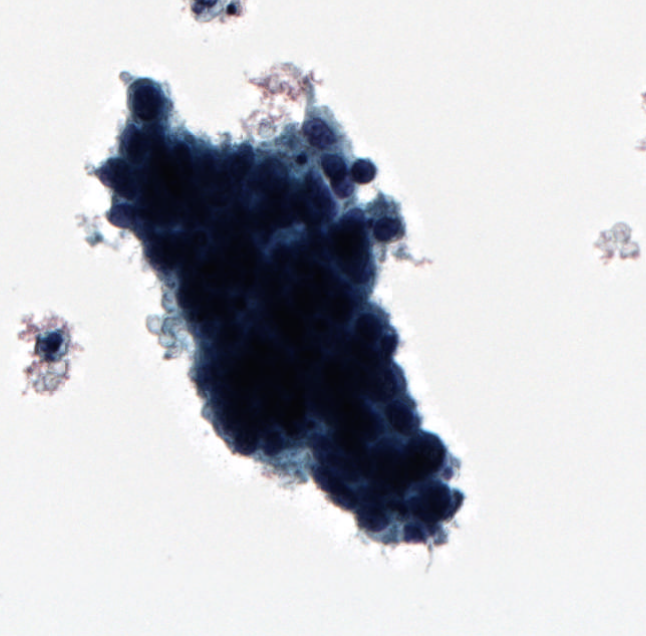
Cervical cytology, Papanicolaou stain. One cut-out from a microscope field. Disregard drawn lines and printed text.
{"finding": "adenocarcinoma, NOS", "category": "epithelial cell abnormality, glandular"}